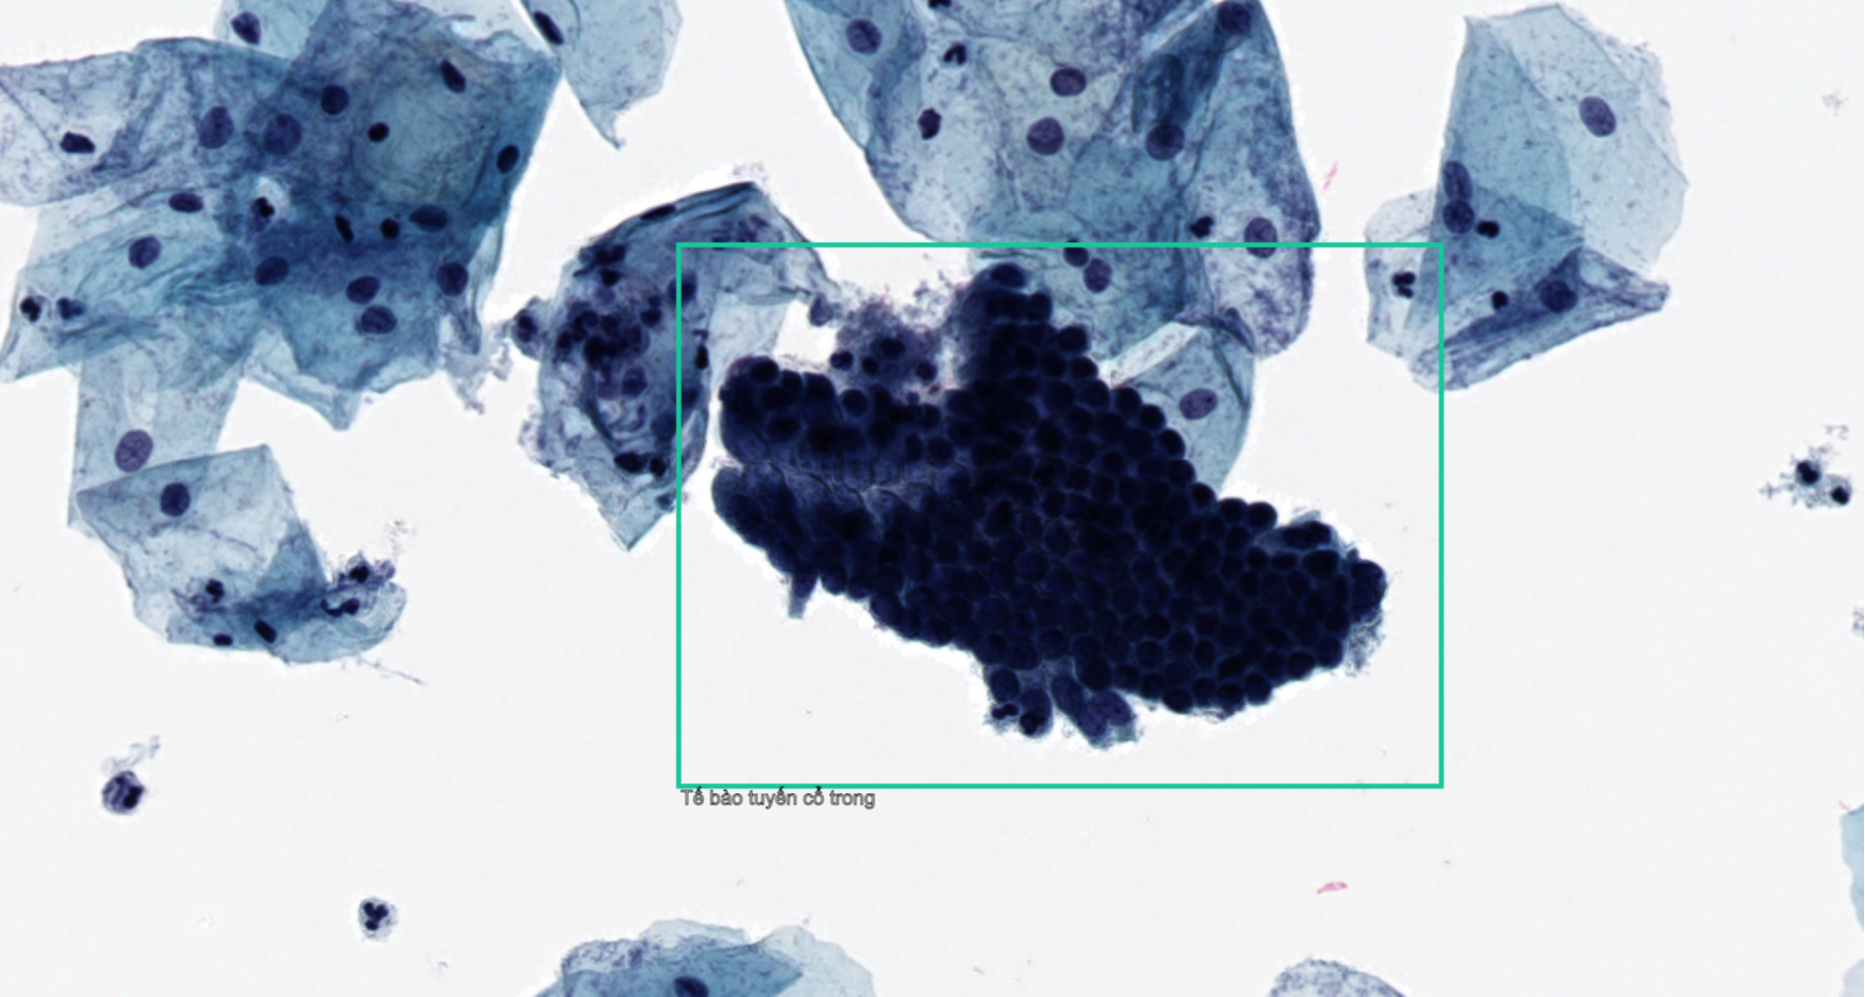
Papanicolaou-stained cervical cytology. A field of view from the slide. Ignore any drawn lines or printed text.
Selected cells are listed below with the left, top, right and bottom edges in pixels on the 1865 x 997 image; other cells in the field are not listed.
1. Gardnerella vaginalis (shift in flora suggestive of bacterial vaginosis): left=11, top=0, right=456, bottom=311
2. Intermediate squamous cell(s): left=35, top=447, right=366, bottom=668
3. Endocervical glandular cell(s): left=679, top=245, right=1442, bottom=787
4. Intermediate squamous cell(s): left=780, top=0, right=951, bottom=193
5. Gardnerella vaginalis (shift in flora suggestive of bacterial vaginosis): left=975, top=0, right=1275, bottom=223
6. Intermediate squamous cell(s): left=1374, top=0, right=1790, bottom=362